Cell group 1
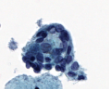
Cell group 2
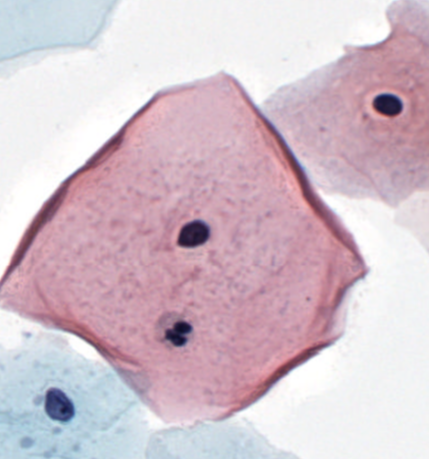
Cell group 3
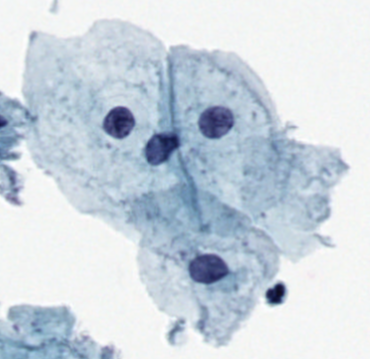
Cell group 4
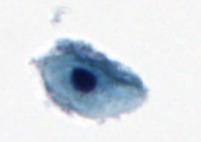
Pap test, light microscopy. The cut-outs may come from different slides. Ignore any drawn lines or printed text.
Cell group 1: high-grade squamous intraepithelial lesion (HSIL)
Cell group 2: superficial squamous cell(s)
Cell group 3: intermediate squamous cell(s)
Cell group 4: squamous metaplasia